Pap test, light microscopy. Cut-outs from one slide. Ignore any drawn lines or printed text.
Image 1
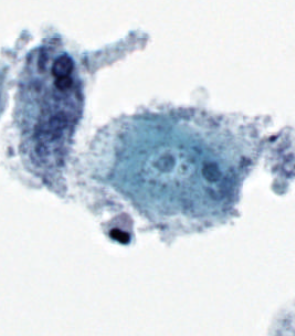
Shift in flora suggestive of bacterial vaginosis.
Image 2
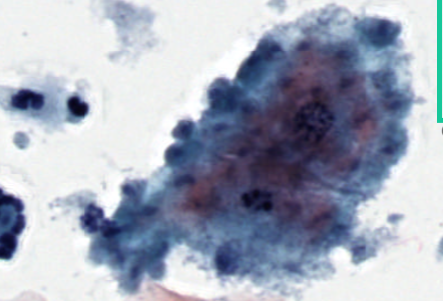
This shows shift in flora suggestive of bacterial vaginosis.
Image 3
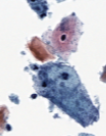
Seen here: shift in flora suggestive of bacterial vaginosis (category: organism).
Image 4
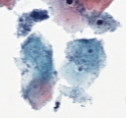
Interpretation: shift in flora suggestive of bacterial vaginosis.
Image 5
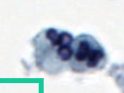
The finding here is polymorphonuclear neutrophil(s).